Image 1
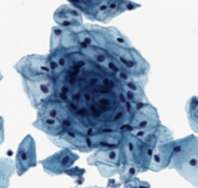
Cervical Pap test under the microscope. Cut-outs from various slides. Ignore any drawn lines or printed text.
The finding here is pregnancy-associated change.
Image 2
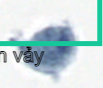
Interpretation: Trichomonas vaginalis.
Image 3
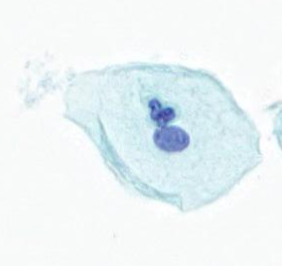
Seen here: intermediate squamous cell(s) (category: normal cellular component).